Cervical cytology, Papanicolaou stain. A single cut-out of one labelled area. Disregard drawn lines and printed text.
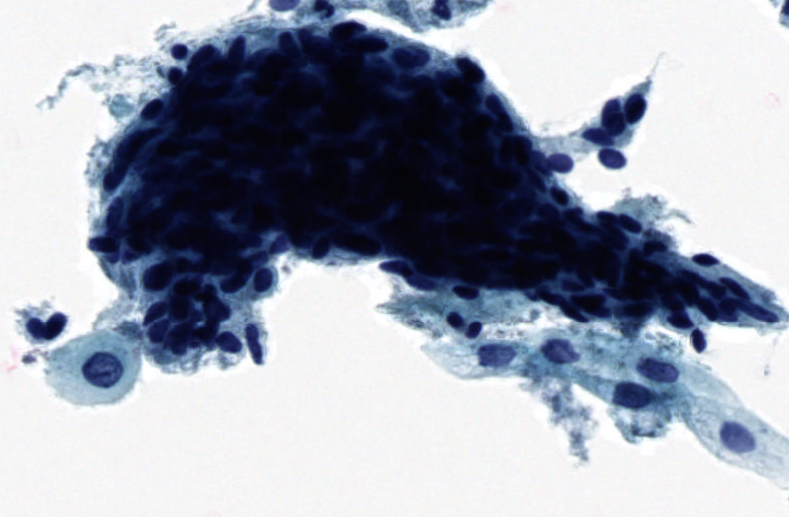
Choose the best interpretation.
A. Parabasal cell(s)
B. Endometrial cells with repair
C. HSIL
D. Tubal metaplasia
A. Parabasal cell(s)